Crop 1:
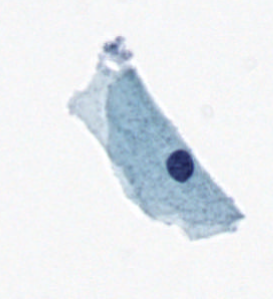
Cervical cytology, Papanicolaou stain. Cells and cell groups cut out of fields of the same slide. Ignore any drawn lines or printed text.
Interpretation: intermediate squamous cell(s).
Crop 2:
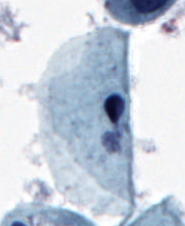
This shows intermediate squamous cell(s).
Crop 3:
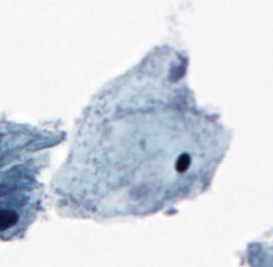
Shift in flora suggestive of bacterial vaginosis. Category: organism.